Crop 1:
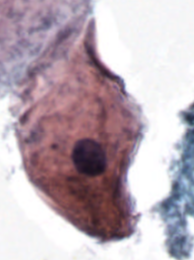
Pap test, light microscopy.
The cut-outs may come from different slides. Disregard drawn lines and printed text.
Interpretation: superficial squamous cell(s).
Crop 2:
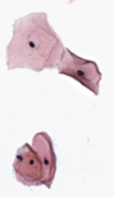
This shows superficial squamous cell(s).
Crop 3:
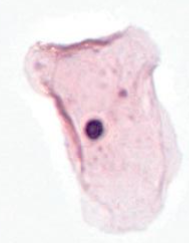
Read as superficial squamous cell(s).
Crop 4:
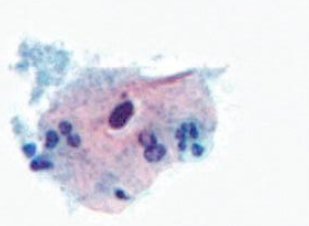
Seen here: superficial squamous cell(s) (category: normal cellular component).
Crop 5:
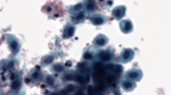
Interpretation: parabasal cell(s).
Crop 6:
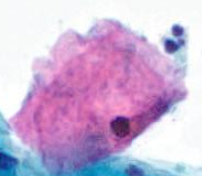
The finding here is superficial squamous cell(s).